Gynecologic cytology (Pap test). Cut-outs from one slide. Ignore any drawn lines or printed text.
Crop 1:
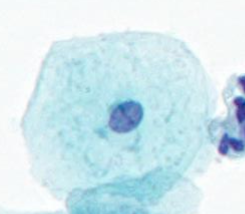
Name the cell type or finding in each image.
Seen here: intermediate squamous cell(s) (category: normal cellular component).
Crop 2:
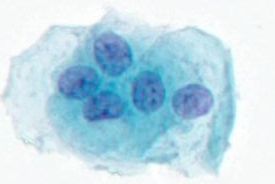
Intermediate squamous cell(s).
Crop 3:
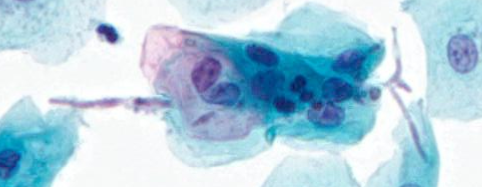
Fungal organisms morphologically consistent with Candida spp.
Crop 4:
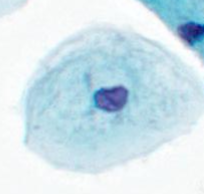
Read as intermediate squamous cell(s).